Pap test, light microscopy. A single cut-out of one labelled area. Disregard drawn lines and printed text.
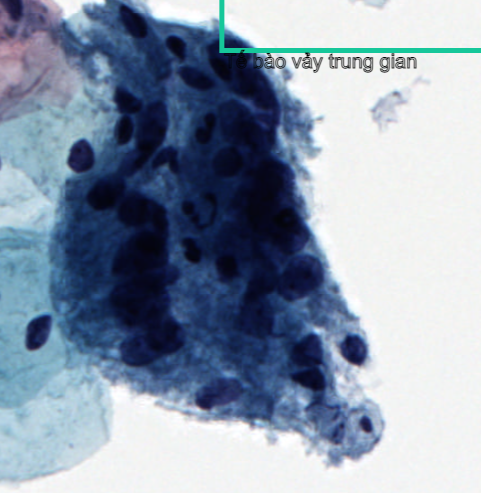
Endocervical glandular cell(s).